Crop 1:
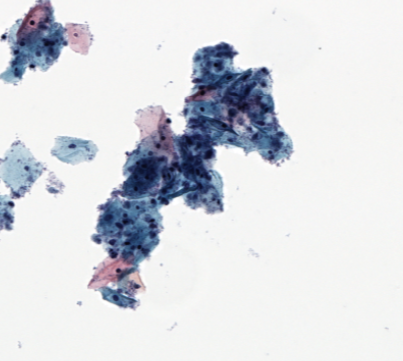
Gynecologic cytology (Pap test).
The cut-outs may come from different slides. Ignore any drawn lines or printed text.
{"finding": "Gardnerella vaginalis", "category": "organism"}
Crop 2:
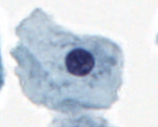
{"finding": "intermediate squamous cell(s)", "category": "normal cellular component"}